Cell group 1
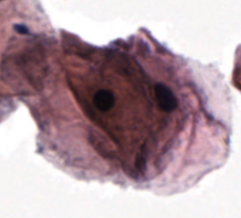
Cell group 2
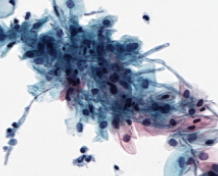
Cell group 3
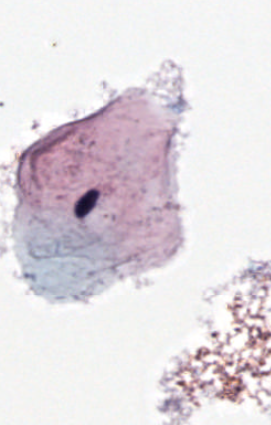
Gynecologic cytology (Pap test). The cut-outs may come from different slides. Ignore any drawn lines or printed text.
Cell group 1: superficial squamous cell(s)
Cell group 2: fungal organisms morphologically consistent with Candida spp.
Cell group 3: superficial squamous cell(s)